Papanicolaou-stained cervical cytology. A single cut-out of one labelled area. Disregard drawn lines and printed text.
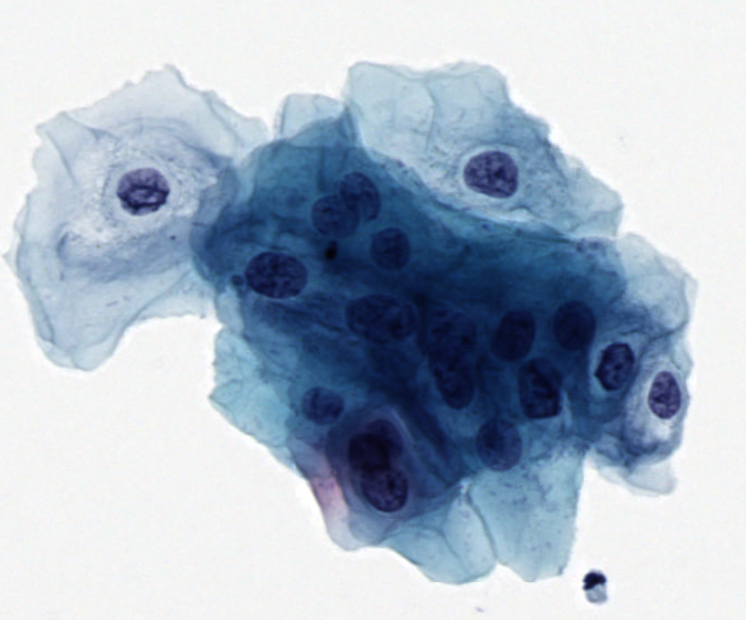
Read as ASC-US.